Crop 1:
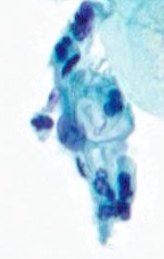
Cervical cytology, Papanicolaou stain.
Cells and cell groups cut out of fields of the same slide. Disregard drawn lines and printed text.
Read as polymorphonuclear neutrophil(s).
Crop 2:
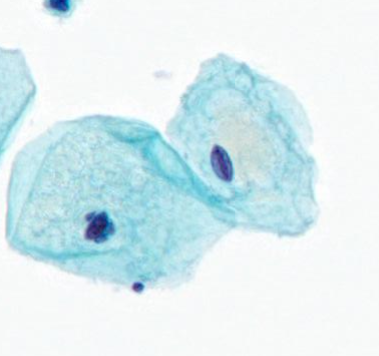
The finding here is intermediate squamous cell(s).
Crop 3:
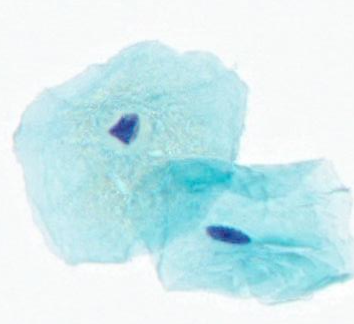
Intermediate squamous cell(s). Category: normal cellular component.
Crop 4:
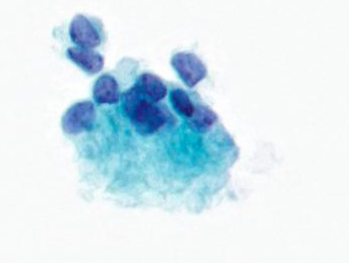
The finding here is endocervical glandular cell(s).
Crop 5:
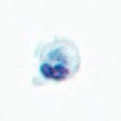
Polymorphonuclear neutrophil(s).